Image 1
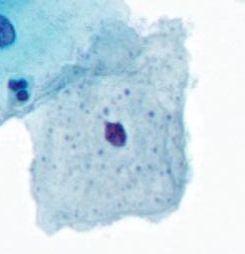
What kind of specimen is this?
Cervical Pap test under the microscope.
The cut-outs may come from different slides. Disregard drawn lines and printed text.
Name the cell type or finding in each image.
Interpretation: superficial squamous cell(s).
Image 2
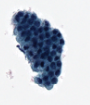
This shows endocervical glandular cell(s).
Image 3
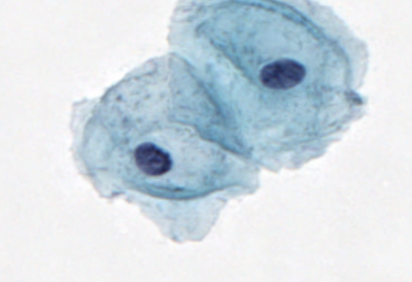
Intermediate squamous cell(s).